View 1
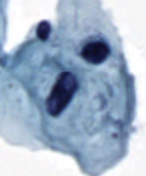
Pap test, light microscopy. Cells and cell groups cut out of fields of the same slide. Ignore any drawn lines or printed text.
Finding: superficial squamous cell(s)
Category: normal cellular component
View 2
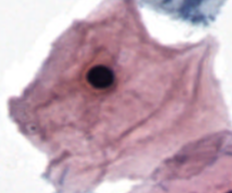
Finding: superficial squamous cell(s)
Category: normal cellular component
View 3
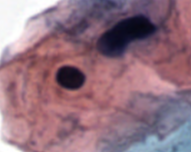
Finding: superficial squamous cell(s)
Category: normal cellular component
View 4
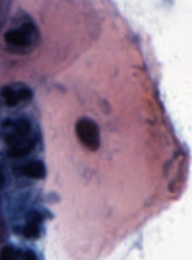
Finding: superficial squamous cell(s)
Category: normal cellular component
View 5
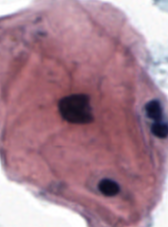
Finding: superficial squamous cell(s)
Category: normal cellular component